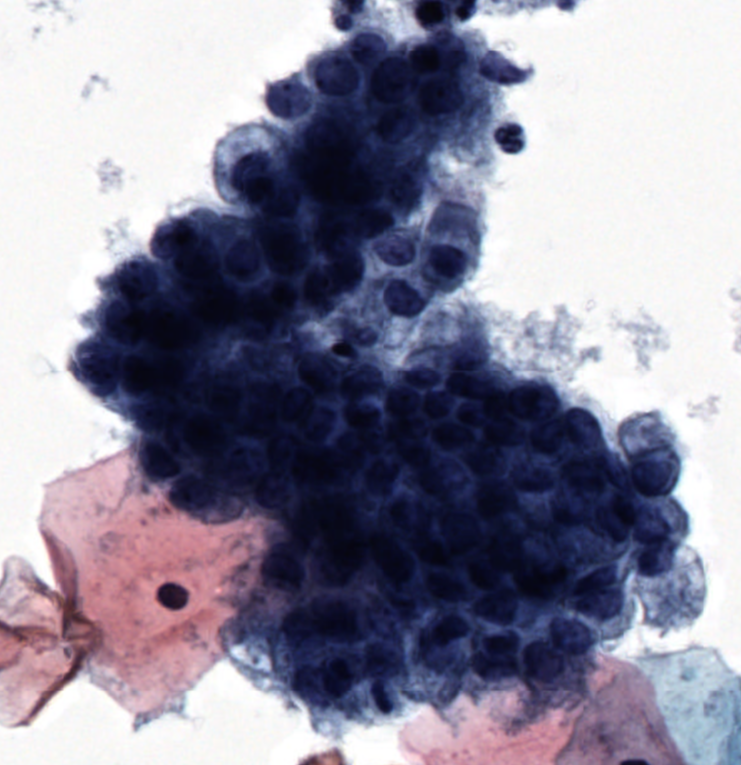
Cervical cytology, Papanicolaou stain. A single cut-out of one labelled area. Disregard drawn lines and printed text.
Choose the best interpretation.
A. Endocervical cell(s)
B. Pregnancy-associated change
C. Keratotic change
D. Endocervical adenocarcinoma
A. Endocervical cell(s)